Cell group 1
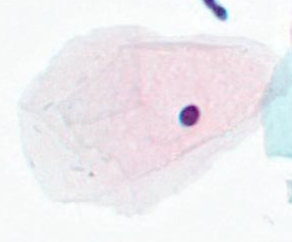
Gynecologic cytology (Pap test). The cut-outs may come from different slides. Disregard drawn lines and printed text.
Seen here: superficial squamous cell(s) (category: normal cellular component).
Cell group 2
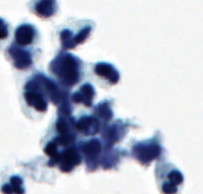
Interpretation: polymorphonuclear neutrophil(s).
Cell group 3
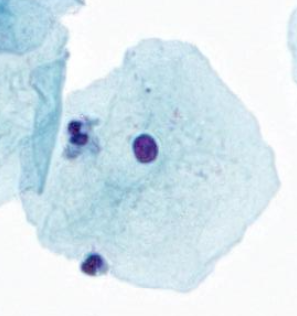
Superficial squamous cell(s). Category: normal cellular component.
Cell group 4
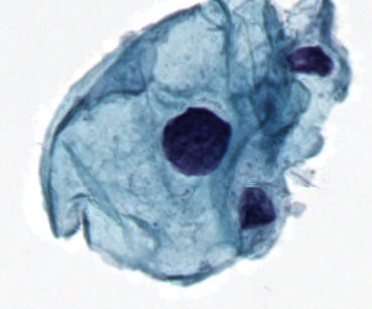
Seen here: LSIL (category: epithelial cell abnormality, squamous).
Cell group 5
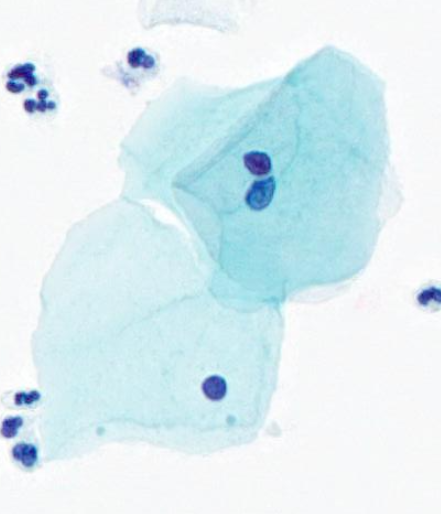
Superficial squamous cell(s).
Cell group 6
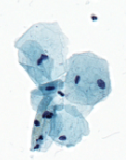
This shows intermediate squamous cell(s).